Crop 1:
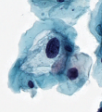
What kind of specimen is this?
Papanicolaou-stained cervical cytology.
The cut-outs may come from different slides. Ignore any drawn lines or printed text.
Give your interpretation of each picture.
The finding here is low-grade squamous intraepithelial lesion (LSIL).
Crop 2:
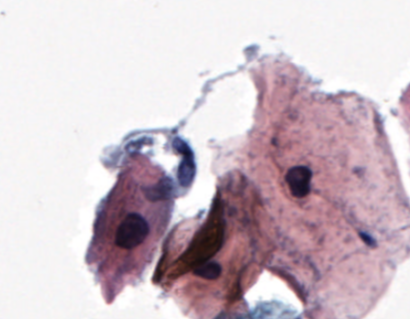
Fungal organisms morphologically consistent with Candida spp.
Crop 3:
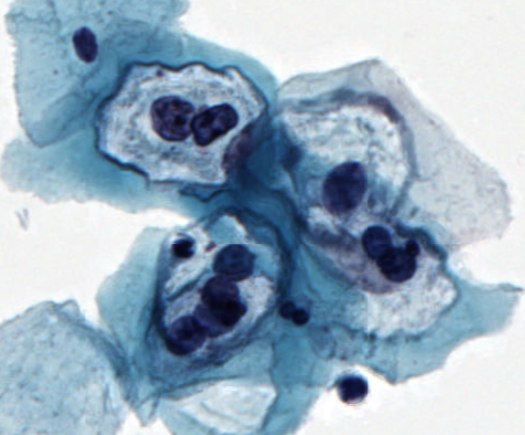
Seen here: low-grade squamous intraepithelial lesion (LSIL) (category: epithelial cell abnormality, squamous).